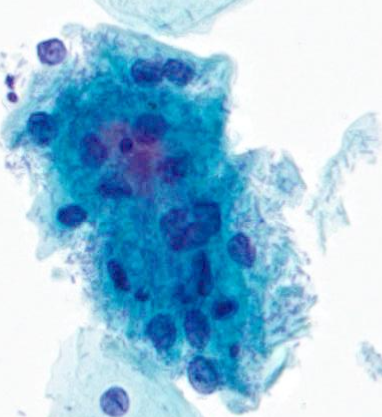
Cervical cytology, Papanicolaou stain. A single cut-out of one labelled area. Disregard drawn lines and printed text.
Finding: intermediate squamous cell(s)
Category: normal cellular component